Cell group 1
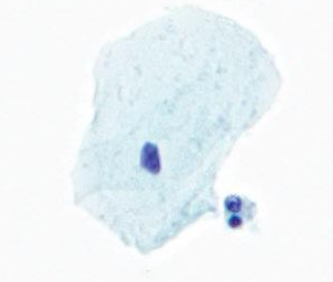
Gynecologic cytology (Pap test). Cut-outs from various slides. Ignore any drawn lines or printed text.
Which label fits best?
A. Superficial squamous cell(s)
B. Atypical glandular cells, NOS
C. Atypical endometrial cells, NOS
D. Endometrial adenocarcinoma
A. Superficial squamous cell(s)
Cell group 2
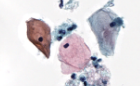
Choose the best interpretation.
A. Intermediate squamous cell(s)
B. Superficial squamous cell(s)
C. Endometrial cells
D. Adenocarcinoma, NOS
B. Superficial squamous cell(s)
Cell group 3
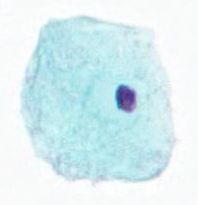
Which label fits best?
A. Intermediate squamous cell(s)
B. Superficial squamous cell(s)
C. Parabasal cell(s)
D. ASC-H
A. Intermediate squamous cell(s)